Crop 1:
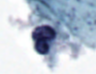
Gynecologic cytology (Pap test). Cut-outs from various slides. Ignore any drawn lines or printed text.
{"finding": "neutrophil(s)"}
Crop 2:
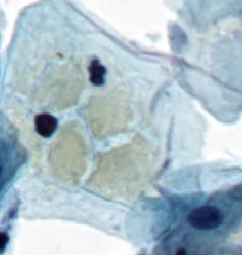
{"finding": "intermediate squamous cell(s)", "category": "normal cellular component"}
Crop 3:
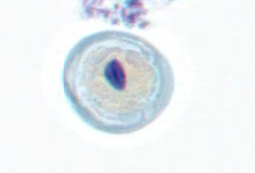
{"finding": "squamous cell(s) with a perinuclear halo"}
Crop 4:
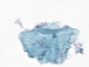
{"finding": "Gardnerella vaginalis", "category": "organism"}
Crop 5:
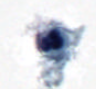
{"finding": "neutrophil(s)"}